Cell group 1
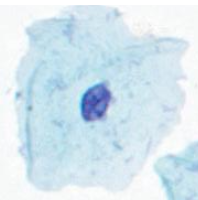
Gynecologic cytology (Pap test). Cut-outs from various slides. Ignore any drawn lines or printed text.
Interpretation: intermediate squamous cell(s).
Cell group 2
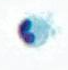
The finding here is neutrophil(s).
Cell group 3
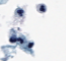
Read as neutrophil(s).